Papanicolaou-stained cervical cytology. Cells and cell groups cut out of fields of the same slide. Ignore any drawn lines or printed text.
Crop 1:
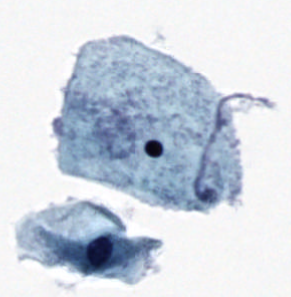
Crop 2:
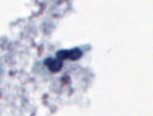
Crop 1: Gardnerella vaginalis
Crop 2: neutrophil(s)